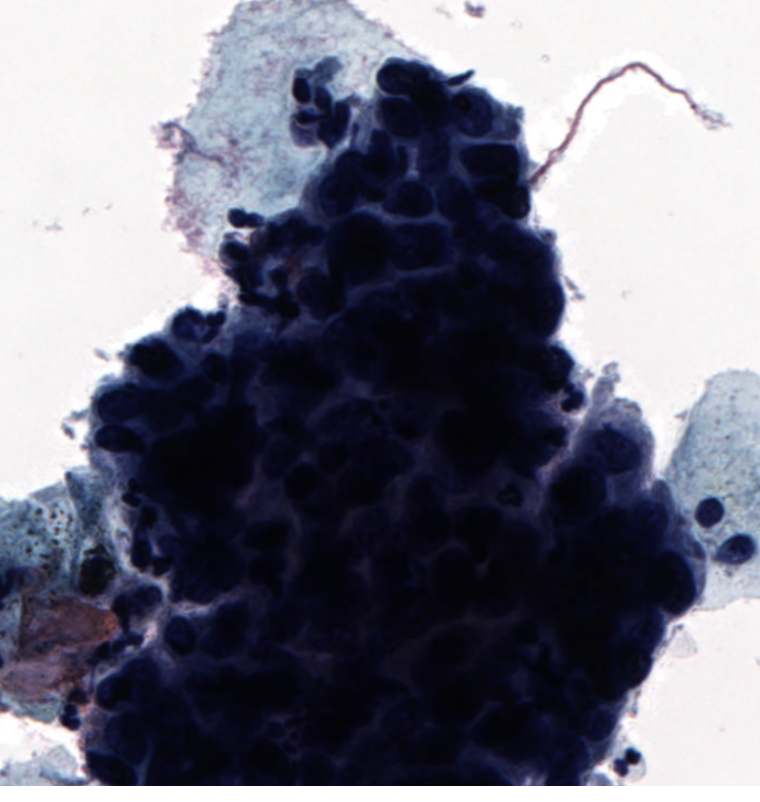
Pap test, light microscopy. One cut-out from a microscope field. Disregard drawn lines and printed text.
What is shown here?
Squamous cell carcinoma. Category: epithelial cell abnormality, squamous.